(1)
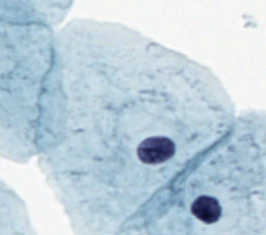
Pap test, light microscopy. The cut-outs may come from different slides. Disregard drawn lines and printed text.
Seen here: intermediate squamous cell(s) (category: normal cellular component).
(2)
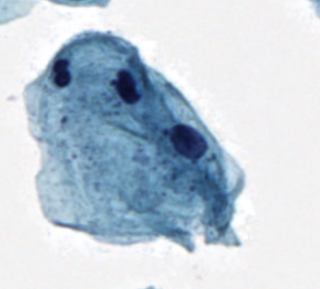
This shows intermediate squamous cell(s).
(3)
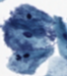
Seen here: shift in flora suggestive of bacterial vaginosis (category: organism).
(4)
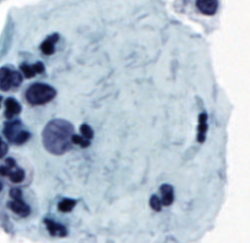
Intermediate squamous cell(s). Category: normal cellular component.
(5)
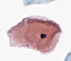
Read as superficial squamous cell(s).
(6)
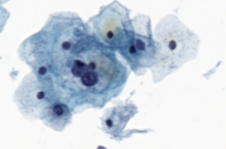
Seen here: LSIL (category: epithelial cell abnormality, squamous).